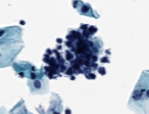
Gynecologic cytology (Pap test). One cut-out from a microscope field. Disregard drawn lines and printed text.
The finding here is neutrophil(s).